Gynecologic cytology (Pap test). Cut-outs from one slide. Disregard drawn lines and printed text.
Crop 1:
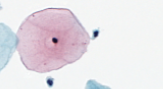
Finding: superficial squamous cell(s)
Category: normal cellular component
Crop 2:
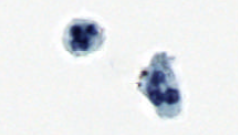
Finding: neutrophil(s)
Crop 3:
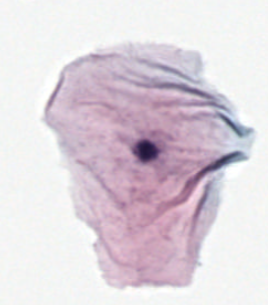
Finding: superficial squamous cell(s)
Category: normal cellular component
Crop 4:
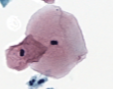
Finding: superficial squamous cell(s)
Category: normal cellular component
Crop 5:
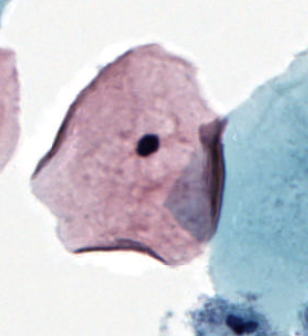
Finding: superficial squamous cell(s)
Category: normal cellular component